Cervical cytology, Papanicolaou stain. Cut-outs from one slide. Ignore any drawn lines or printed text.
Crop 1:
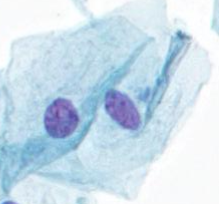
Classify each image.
Seen here: intermediate squamous cell(s) (category: normal cellular component).
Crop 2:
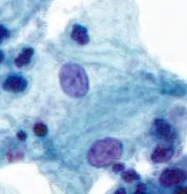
Seen here: intermediate squamous cell(s) (category: normal cellular component).
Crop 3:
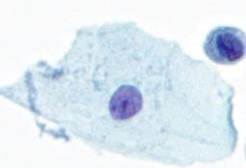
Intermediate squamous cell(s). Category: normal cellular component.
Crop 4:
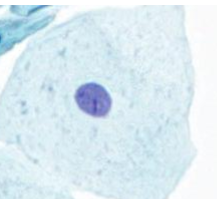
Intermediate squamous cell(s). Category: normal cellular component.
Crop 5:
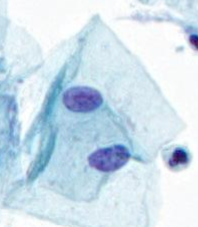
Intermediate squamous cell(s). Category: normal cellular component.
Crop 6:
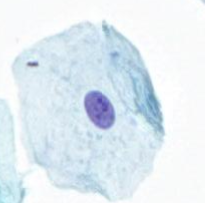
The finding here is intermediate squamous cell(s).